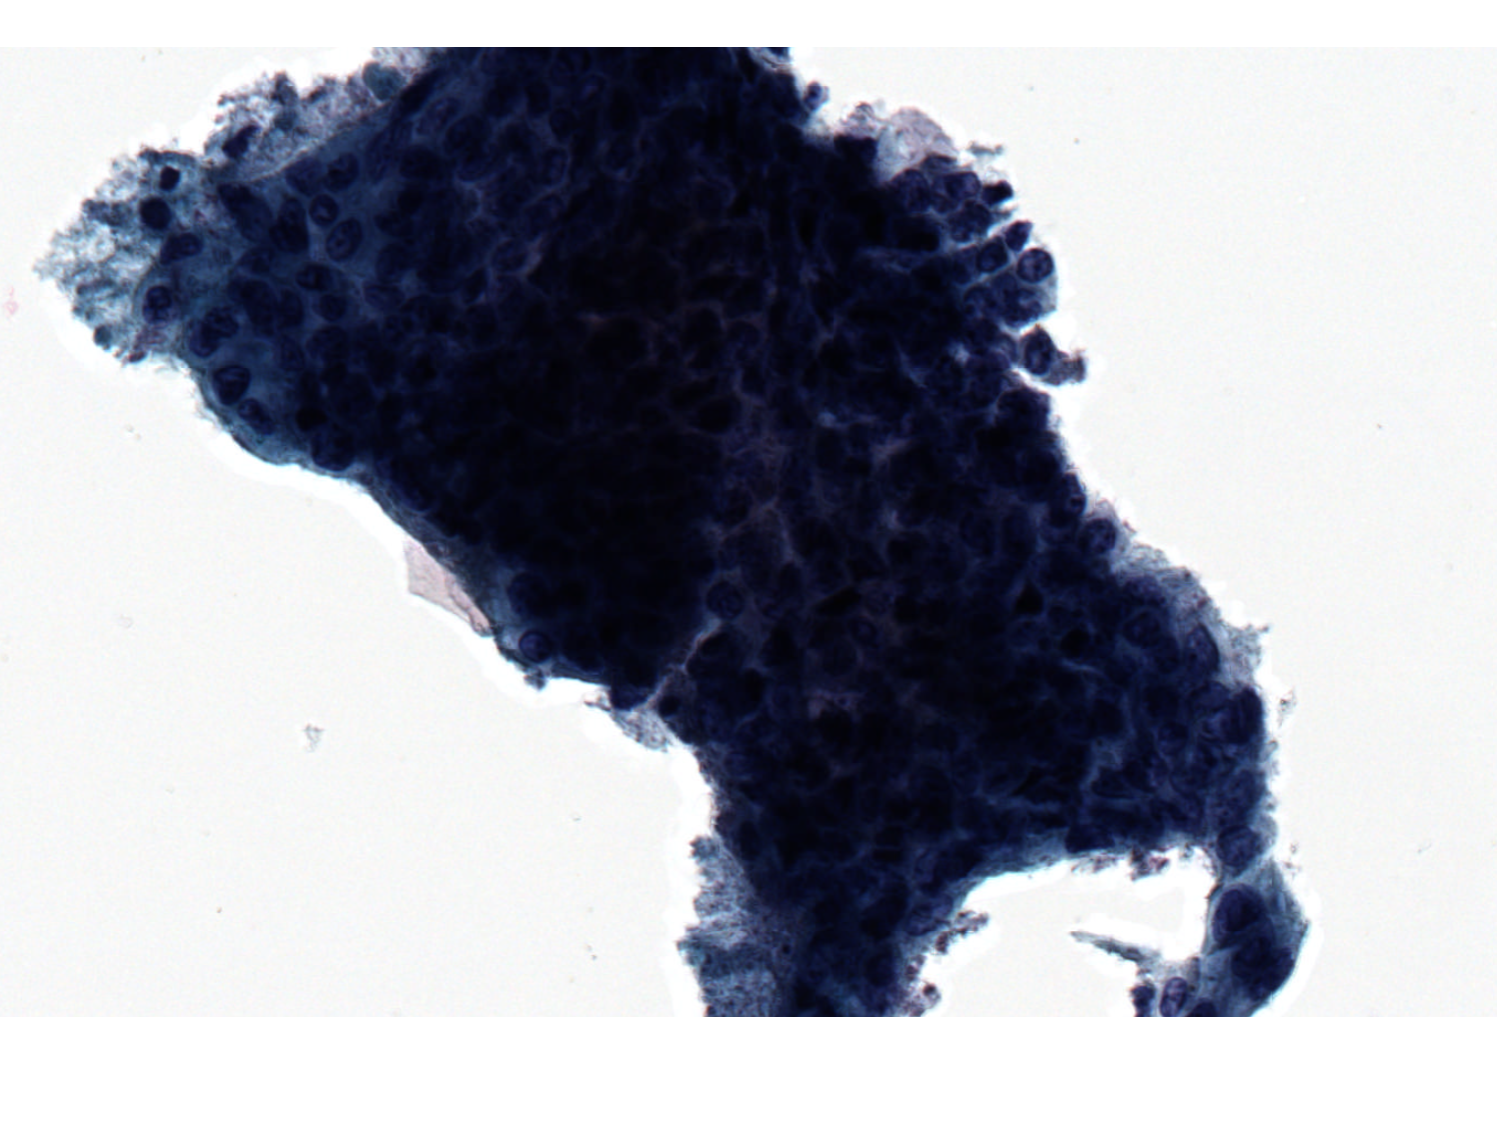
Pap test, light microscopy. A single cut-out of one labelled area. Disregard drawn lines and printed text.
{"finding": "atypical glandular cells, favor neoplastic", "category": "epithelial cell abnormality, glandular"}